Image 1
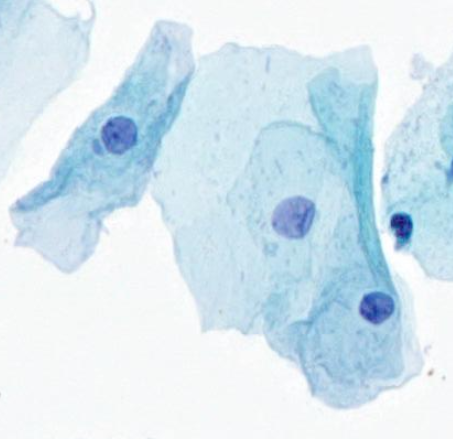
Papanicolaou-stained cervical cytology.
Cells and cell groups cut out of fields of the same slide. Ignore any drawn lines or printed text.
{"finding": "intermediate squamous cell(s)", "category": "normal cellular component"}
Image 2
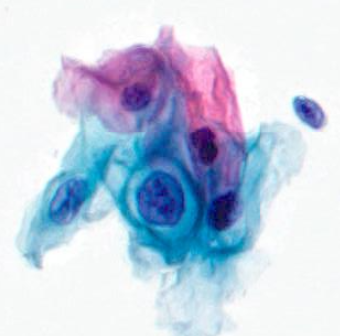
{"finding": "LSIL", "category": "epithelial cell abnormality, squamous"}
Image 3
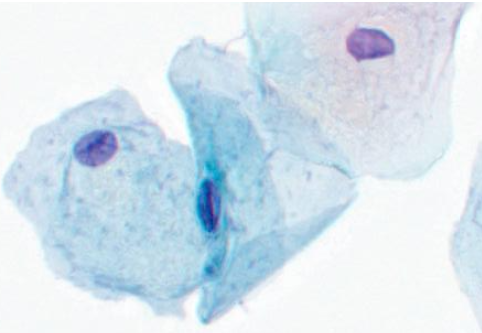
{"finding": "intermediate squamous cell(s)", "category": "normal cellular component"}
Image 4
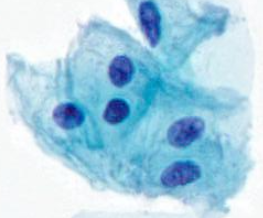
{"finding": "intermediate squamous cell(s)", "category": "normal cellular component"}
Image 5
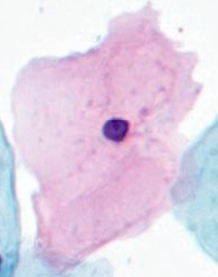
{"finding": "superficial squamous cell(s)", "category": "normal cellular component"}